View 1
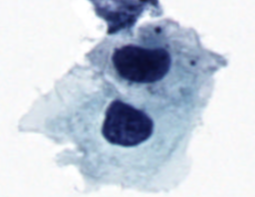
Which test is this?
Papanicolaou-stained cervical cytology.
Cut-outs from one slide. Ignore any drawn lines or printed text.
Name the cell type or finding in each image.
This shows ASC-H.
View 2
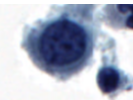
High-grade squamous intraepithelial lesion (HSIL). Category: epithelial cell abnormality, squamous.
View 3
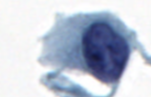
Seen here: ASC-H (category: epithelial cell abnormality, squamous).
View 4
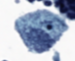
Shift in flora suggestive of bacterial vaginosis. Category: organism.